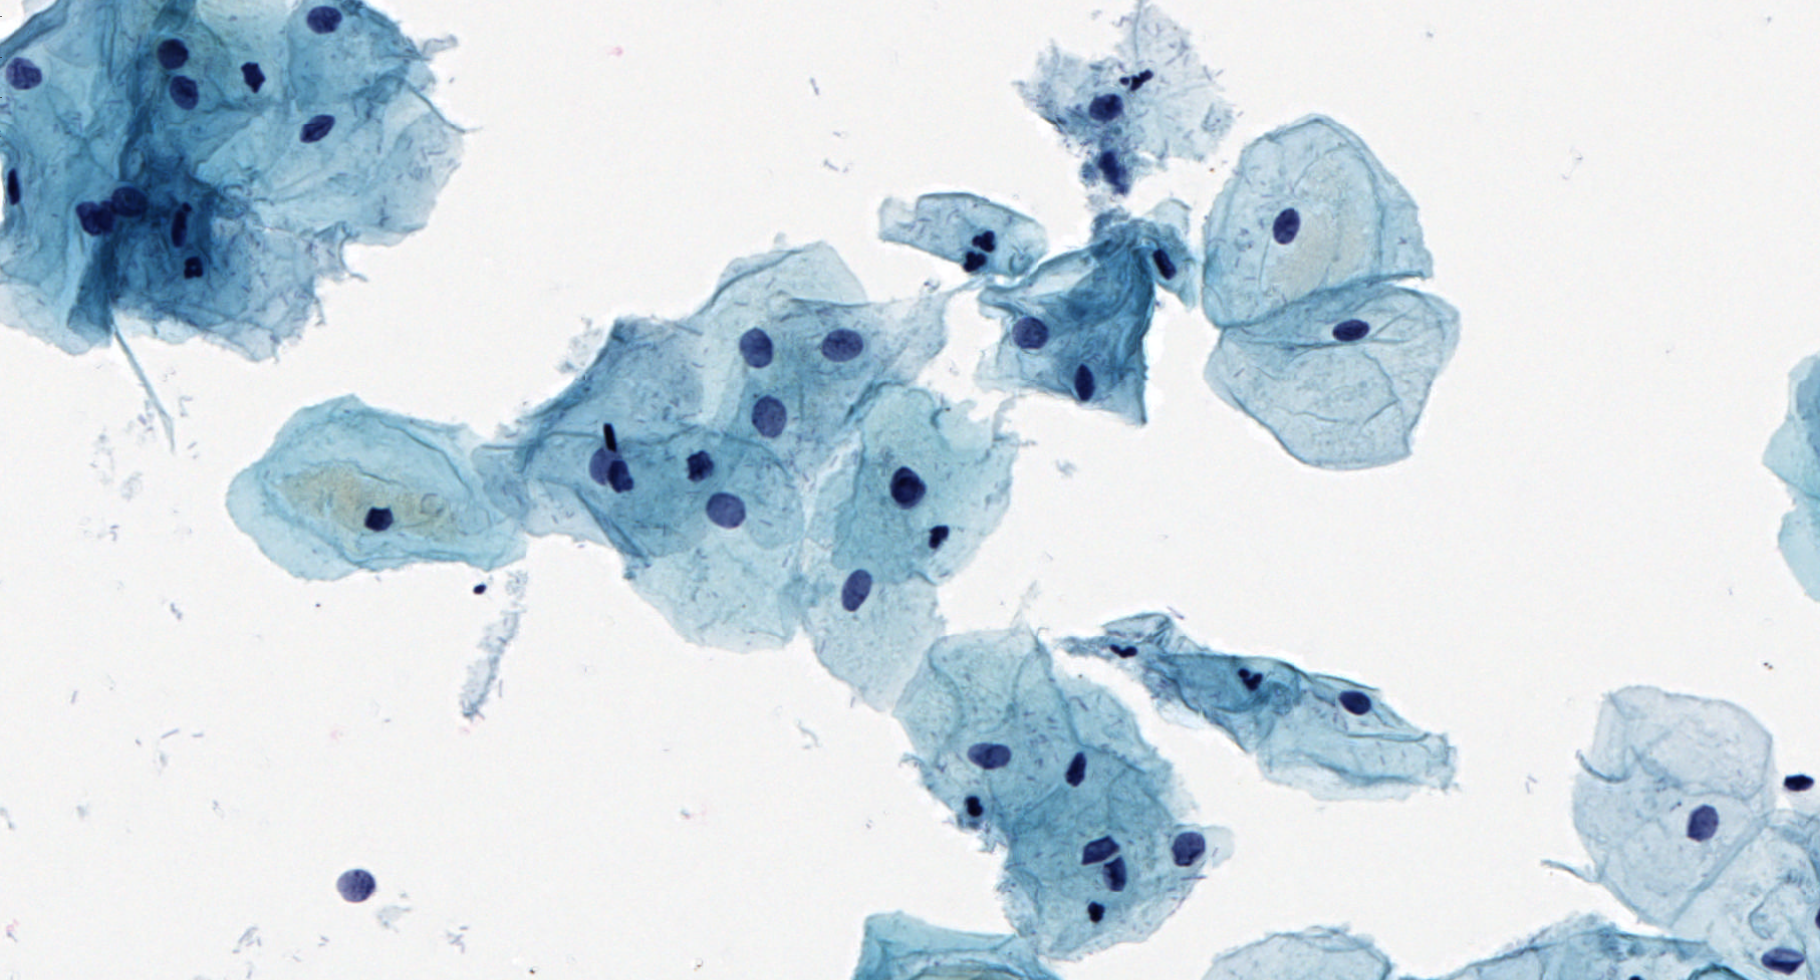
Cervical Pap test under the microscope.
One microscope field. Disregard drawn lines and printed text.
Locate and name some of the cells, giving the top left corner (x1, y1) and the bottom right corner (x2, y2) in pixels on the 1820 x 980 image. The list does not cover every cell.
- x1=186, y1=395, x2=537, y2=591: superficial squamous cell(s)
- x1=206, y1=378, x2=556, y2=638: intermediate squamous cell(s)
- x1=470, y1=217, x2=1021, y2=710: intermediate squamous cell(s)
- x1=532, y1=413, x2=817, y2=685: intermediate squamous cell(s)
- x1=794, y1=362, x2=1029, y2=731: intermediate squamous cell(s)
- x1=1153, y1=616, x2=1496, y2=829: intermediate squamous cell(s)
- x1=1164, y1=281, x2=1480, y2=492: intermediate squamous cell(s)
- x1=1181, y1=96, x2=1475, y2=499: superficial squamous cell(s)